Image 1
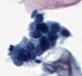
Pap test, light microscopy.
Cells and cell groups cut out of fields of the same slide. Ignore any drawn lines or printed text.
{"finding": "endocervical cell(s)", "category": "normal cellular component"}
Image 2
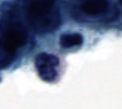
{"finding": "neutrophil(s)"}
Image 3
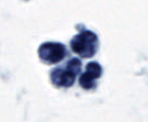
{"finding": "neutrophil(s)"}